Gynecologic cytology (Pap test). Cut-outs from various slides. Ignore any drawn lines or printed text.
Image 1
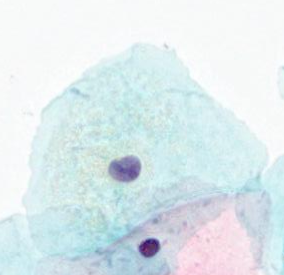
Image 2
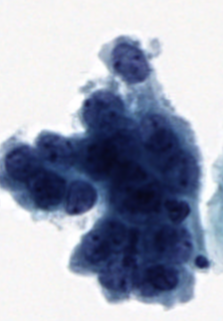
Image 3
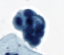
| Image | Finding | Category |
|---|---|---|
| 1 | intermediate squamous cell(s) | normal cellular component |
| 2 | endocervical glandular cell(s) | normal cellular component |
| 3 | squamous metaplasia | non-neoplastic finding |